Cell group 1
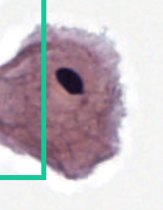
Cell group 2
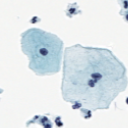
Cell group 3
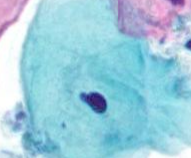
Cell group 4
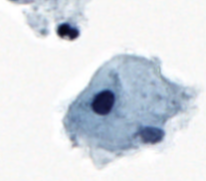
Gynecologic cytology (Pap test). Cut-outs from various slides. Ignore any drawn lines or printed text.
Cell group 1: atypical squamous cells of undetermined significance (ASC-US)
Cell group 2: intermediate squamous cell(s)
Cell group 3: superficial squamous cell(s)
Cell group 4: intermediate squamous cell(s)